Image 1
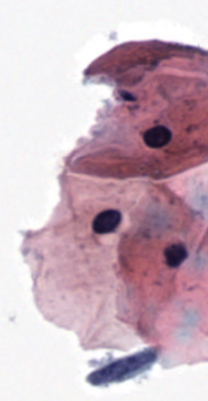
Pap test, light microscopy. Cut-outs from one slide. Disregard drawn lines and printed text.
Seen here: superficial squamous cell(s) (category: normal cellular component).
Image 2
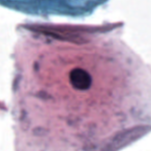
Superficial squamous cell(s).
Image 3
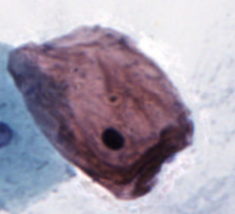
Seen here: superficial squamous cell(s) (category: normal cellular component).
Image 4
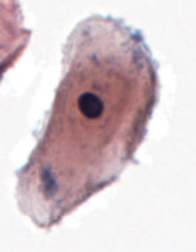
This shows superficial squamous cell(s).
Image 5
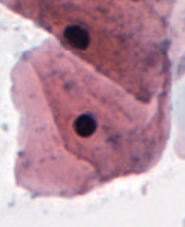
Superficial squamous cell(s).
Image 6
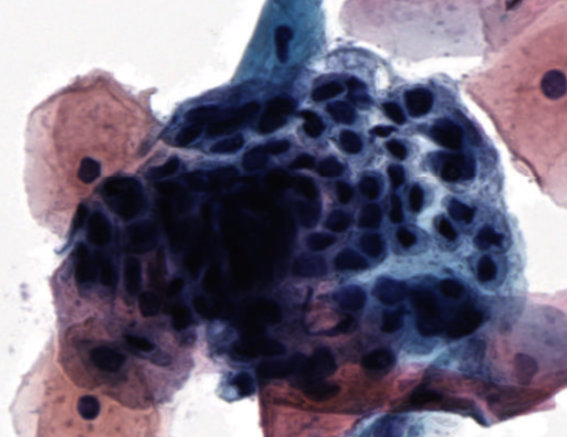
Seen here: endocervical cell(s) (category: normal cellular component).